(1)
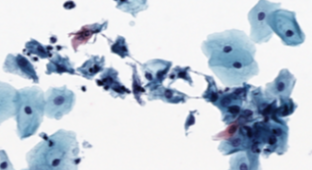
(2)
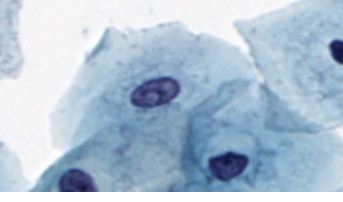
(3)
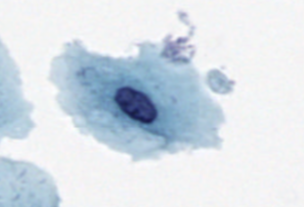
Papanicolaou-stained cervical cytology.
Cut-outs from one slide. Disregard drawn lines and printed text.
Image 1: fungal organisms morphologically consistent with Candida spp.
Image 2: intermediate squamous cell(s)
Image 3: intermediate squamous cell(s)